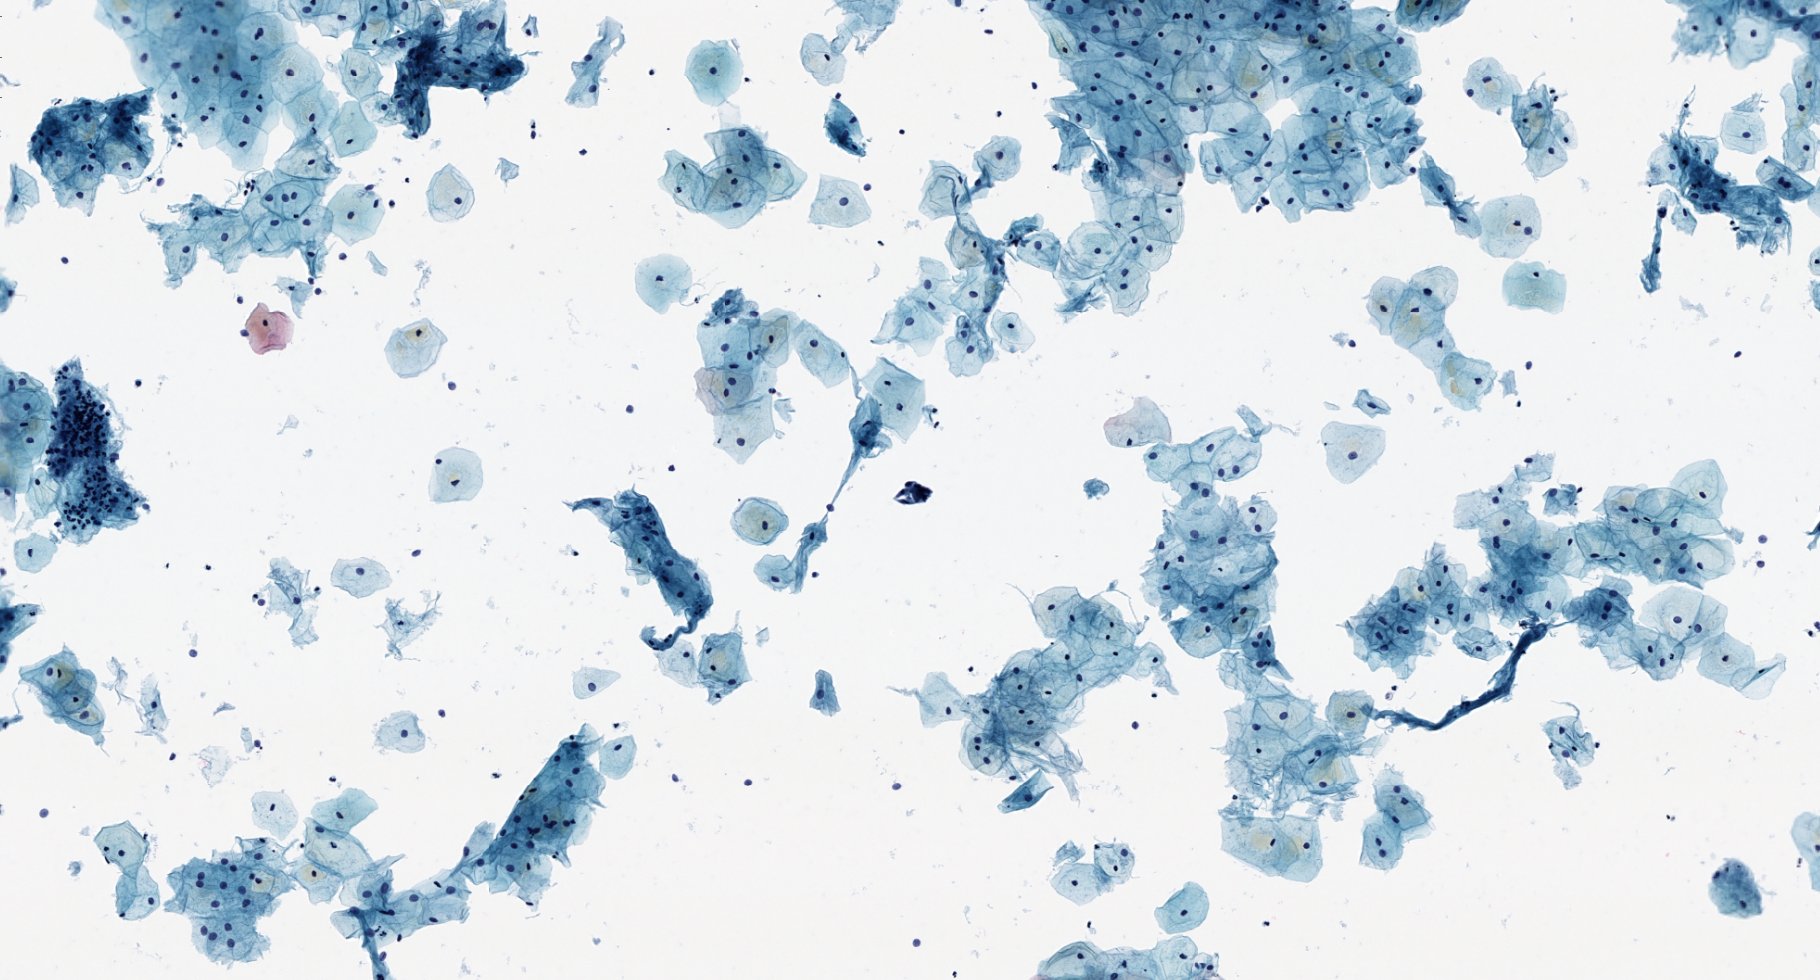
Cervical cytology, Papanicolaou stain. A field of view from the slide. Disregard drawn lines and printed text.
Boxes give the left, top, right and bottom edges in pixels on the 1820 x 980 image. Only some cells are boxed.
1. Squamous metaplasia: left=882, top=466, right=963, bottom=525
2. Squamous metaplasia: left=887, top=474, right=946, bottom=516